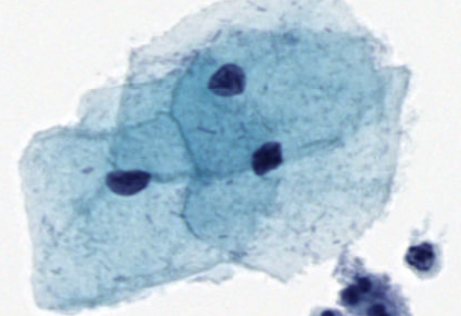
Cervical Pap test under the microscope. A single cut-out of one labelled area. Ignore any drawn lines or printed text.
The finding here is intermediate squamous cell(s).